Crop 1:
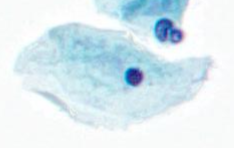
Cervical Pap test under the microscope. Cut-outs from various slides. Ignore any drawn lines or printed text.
Intermediate squamous cell(s). Category: normal cellular component.
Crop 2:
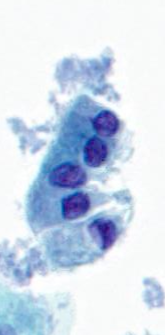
Read as endocervical cell(s).